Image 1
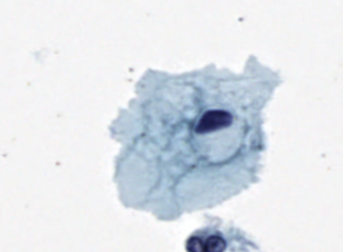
Cervical cytology, Papanicolaou stain.
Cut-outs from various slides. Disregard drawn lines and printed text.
This shows superficial squamous cell(s).
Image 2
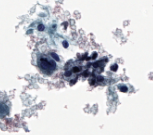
HSIL. Category: epithelial cell abnormality, squamous.
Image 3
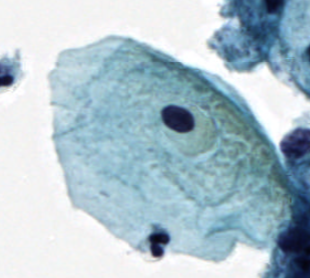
Read as intermediate squamous cell(s).
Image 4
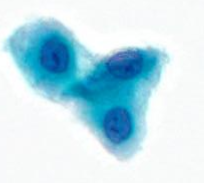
Interpretation: squamous metaplasia.
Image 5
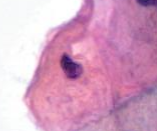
Superficial squamous cell(s). Category: normal cellular component.
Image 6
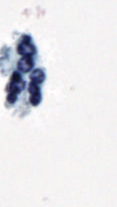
The finding here is polymorphonuclear neutrophil(s).